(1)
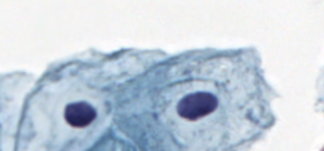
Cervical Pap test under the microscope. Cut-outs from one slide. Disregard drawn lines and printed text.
{"finding": "intermediate squamous cell(s)", "category": "normal cellular component"}
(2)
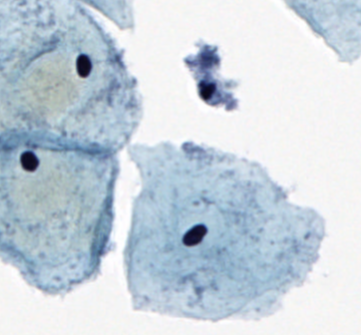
{"finding": "superficial squamous cell(s)", "category": "normal cellular component"}
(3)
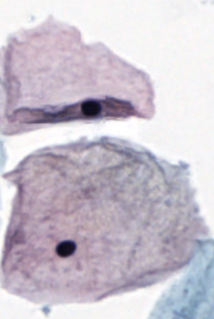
{"finding": "superficial squamous cell(s)", "category": "normal cellular component"}
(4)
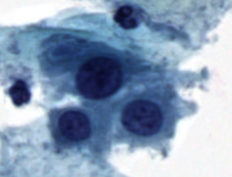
{"finding": "squamous metaplasia", "category": "non-neoplastic finding"}